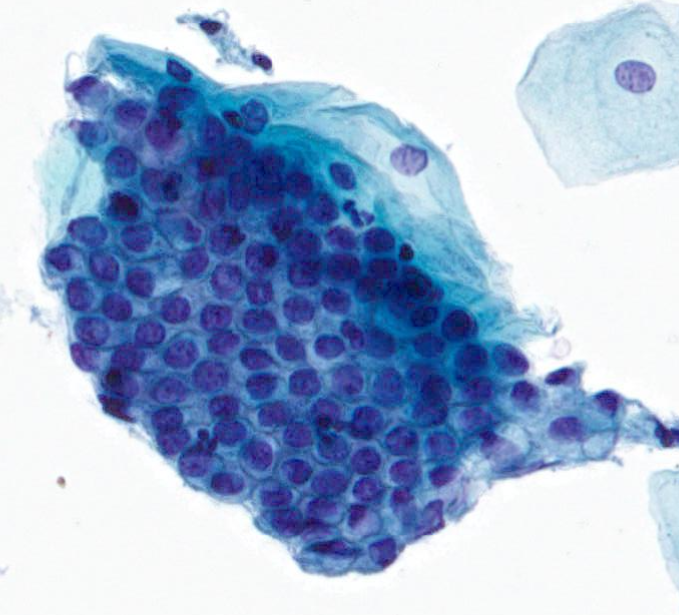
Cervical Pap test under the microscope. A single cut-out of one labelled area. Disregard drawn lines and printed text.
Read as endocervical glandular cell(s).